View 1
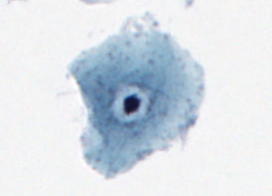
Cervical Pap test under the microscope.
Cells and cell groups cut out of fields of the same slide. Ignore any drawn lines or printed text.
Read as squamous cell(s) with a perinuclear halo.
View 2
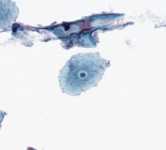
Squamous cell(s) with a perinuclear halo.
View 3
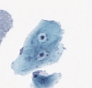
Squamous cell(s) with a perinuclear halo.
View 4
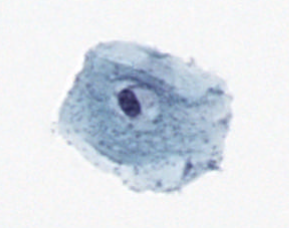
Interpretation: squamous cell(s) with a perinuclear halo.